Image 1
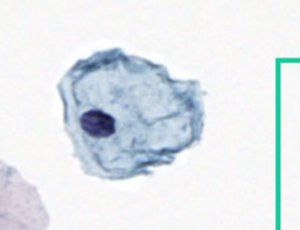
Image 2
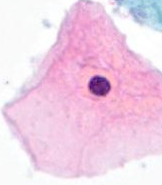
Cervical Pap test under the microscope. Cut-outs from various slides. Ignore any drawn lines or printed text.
Image 1: intermediate squamous cell(s)
Image 2: superficial squamous cell(s)